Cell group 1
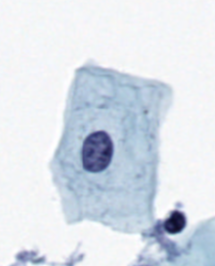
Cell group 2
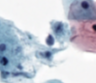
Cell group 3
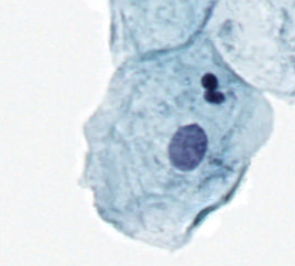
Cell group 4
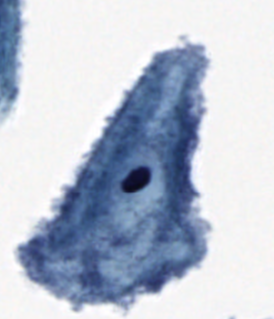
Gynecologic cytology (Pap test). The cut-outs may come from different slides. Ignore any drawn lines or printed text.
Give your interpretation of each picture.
Cell group 1: intermediate squamous cell(s)
Cell group 2: Trichomonas vaginalis
Cell group 3: intermediate squamous cell(s)
Cell group 4: Gardnerella vaginalis (shift in flora suggestive of bacterial vaginosis)